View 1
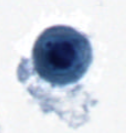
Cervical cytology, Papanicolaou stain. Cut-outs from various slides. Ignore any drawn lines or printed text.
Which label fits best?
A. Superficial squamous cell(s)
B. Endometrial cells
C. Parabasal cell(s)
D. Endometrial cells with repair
C. Parabasal cell(s)
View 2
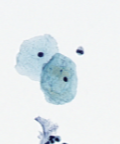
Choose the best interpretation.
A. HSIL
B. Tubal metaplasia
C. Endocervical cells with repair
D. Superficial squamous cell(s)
D. Superficial squamous cell(s)